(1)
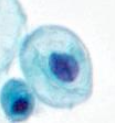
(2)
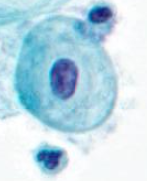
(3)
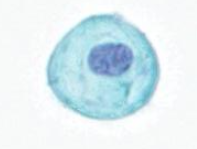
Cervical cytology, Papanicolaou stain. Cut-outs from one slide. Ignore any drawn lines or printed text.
Image 1: squamous metaplasia
Image 2: ASC-US
Image 3: squamous cell(s) with repair